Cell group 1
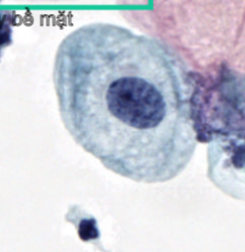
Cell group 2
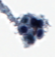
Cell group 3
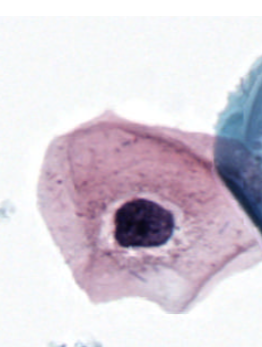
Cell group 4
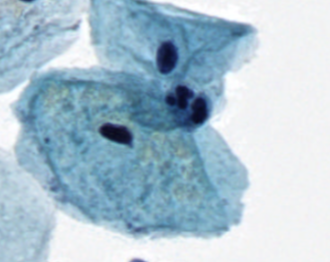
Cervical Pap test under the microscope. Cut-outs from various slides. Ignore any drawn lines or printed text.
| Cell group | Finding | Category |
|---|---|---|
| 1 | parabasal cell(s) | normal cellular component |
| 2 | neutrophil(s) | - |
| 3 | atypical squamous cells of undetermined significance (ASC-US) | epithelial cell abnormality, squamous |
| 4 | intermediate squamous cell(s) | normal cellular component |